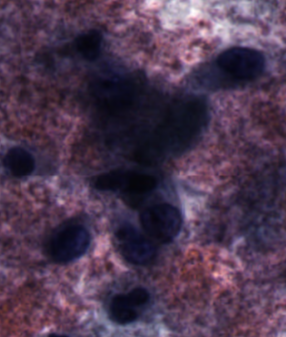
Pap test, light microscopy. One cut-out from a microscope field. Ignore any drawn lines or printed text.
{"finding": "squamous cell carcinoma", "category": "epithelial cell abnormality, squamous"}